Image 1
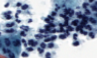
Pap test, light microscopy.
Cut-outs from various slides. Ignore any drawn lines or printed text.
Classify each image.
Read as neutrophil(s).
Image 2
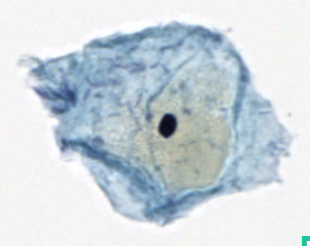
This shows superficial squamous cell(s).
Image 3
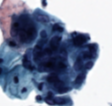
Endocervical cell(s). Category: normal cellular component.